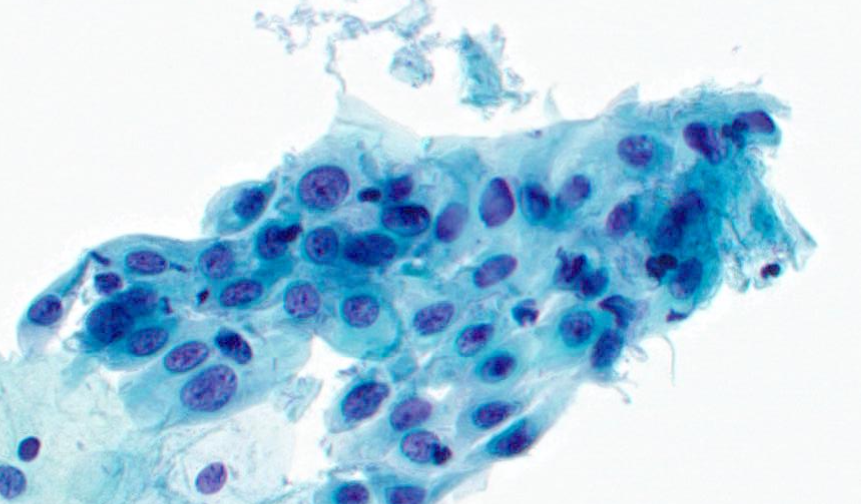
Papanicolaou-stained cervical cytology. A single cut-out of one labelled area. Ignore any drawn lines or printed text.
Interpretation: squamous metaplasia.